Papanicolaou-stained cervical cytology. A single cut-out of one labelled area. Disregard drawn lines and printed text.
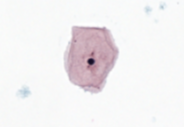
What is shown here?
Read as superficial squamous cell(s).